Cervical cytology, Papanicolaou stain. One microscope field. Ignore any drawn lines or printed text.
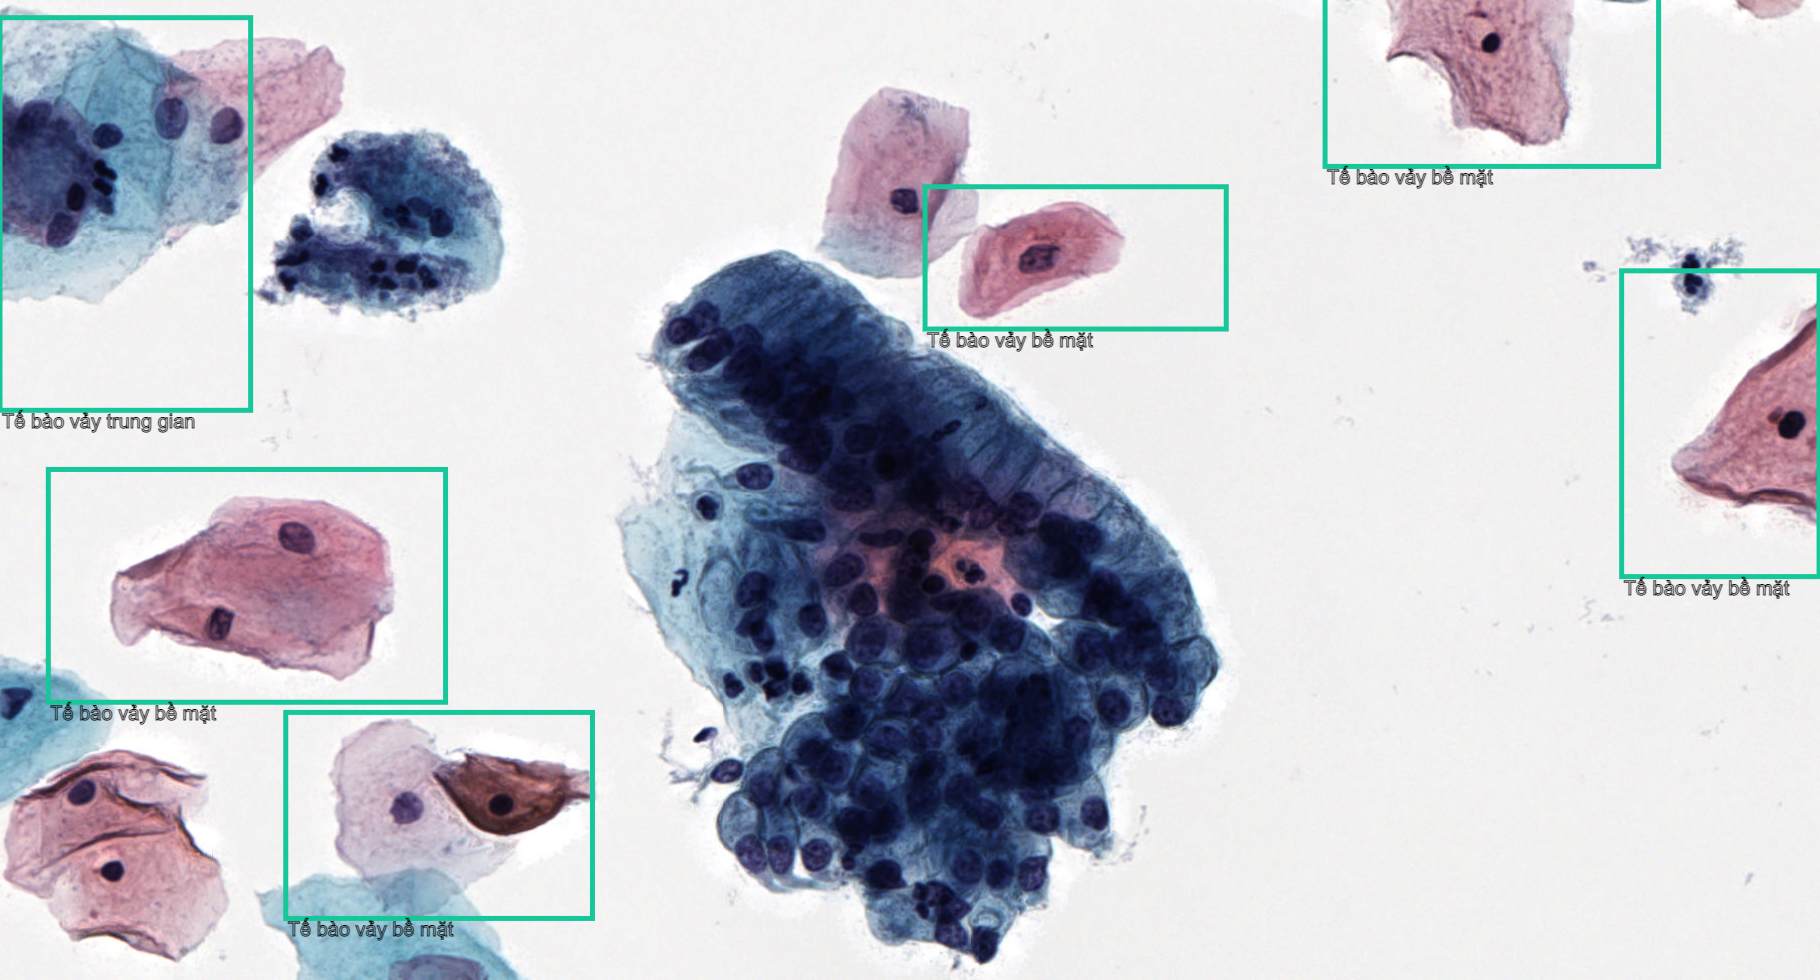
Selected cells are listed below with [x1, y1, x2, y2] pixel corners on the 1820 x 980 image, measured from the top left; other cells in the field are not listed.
- [0, 18, 251, 410]: intermediate squamous cell(s)
- [0, 735, 268, 966]: superficial squamous cell(s)
- [48, 469, 446, 702]: superficial squamous cell(s)
- [329, 92, 531, 280]: intermediate squamous cell(s)
- [925, 187, 1226, 329]: atypical squamous cells of undetermined significance (ASC-US)
- [1098, 770, 1483, 946]: superficial squamous cell(s)
- [1325, 0, 1659, 166]: superficial squamous cell(s)